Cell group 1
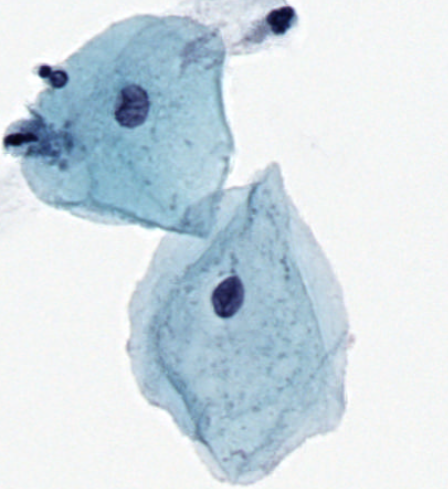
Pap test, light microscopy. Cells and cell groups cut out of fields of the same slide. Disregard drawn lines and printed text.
This shows intermediate squamous cell(s).
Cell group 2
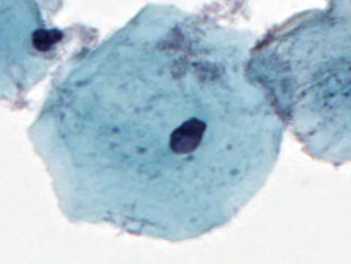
Interpretation: intermediate squamous cell(s).
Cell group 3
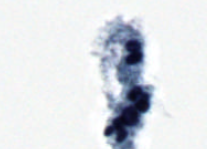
Polymorphonuclear neutrophil(s).
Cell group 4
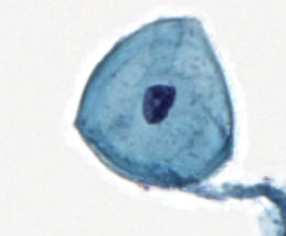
Read as squamous metaplasia.
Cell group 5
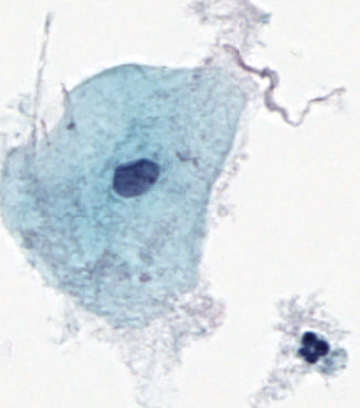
Seen here: intermediate squamous cell(s) (category: normal cellular component).
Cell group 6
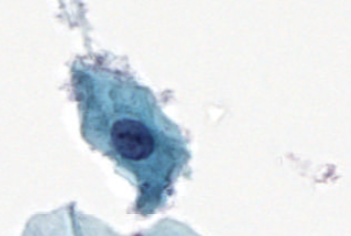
This shows intermediate squamous cell(s).